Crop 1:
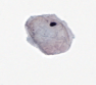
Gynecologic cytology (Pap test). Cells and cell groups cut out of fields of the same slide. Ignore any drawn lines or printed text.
Finding: superficial squamous cell(s)
Category: normal cellular component
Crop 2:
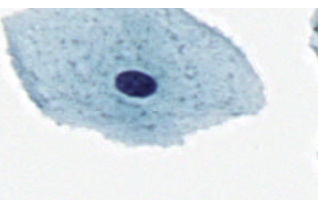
Finding: intermediate squamous cell(s)
Category: normal cellular component
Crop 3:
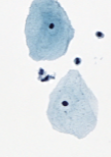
Finding: intermediate squamous cell(s)
Category: normal cellular component
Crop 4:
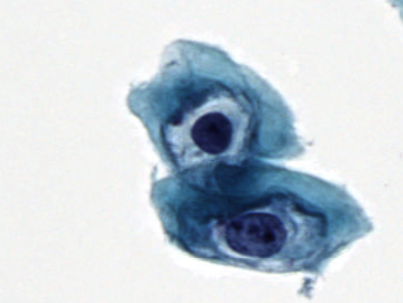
Finding: low-grade squamous intraepithelial lesion (LSIL)
Category: epithelial cell abnormality, squamous
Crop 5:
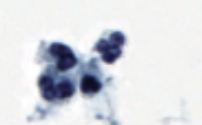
Finding: polymorphonuclear neutrophil(s)